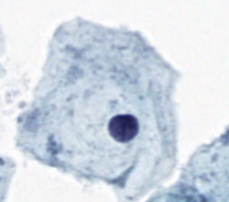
Pap test, light microscopy.
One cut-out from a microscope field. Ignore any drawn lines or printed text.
Seen here: intermediate squamous cell(s) (category: normal cellular component).